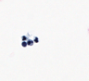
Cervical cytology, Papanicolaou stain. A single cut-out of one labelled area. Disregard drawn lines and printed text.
Finding: polymorphonuclear neutrophil(s)